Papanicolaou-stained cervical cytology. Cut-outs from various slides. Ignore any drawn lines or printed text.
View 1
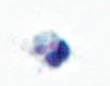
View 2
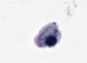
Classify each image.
View 1: neutrophil(s)
View 2: ASC-H